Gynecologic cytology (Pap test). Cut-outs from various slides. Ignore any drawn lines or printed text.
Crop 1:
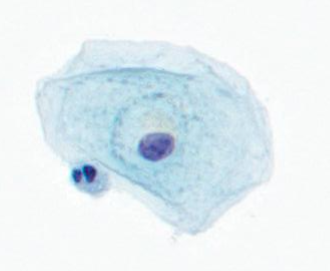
Interpretation: intermediate squamous cell(s).
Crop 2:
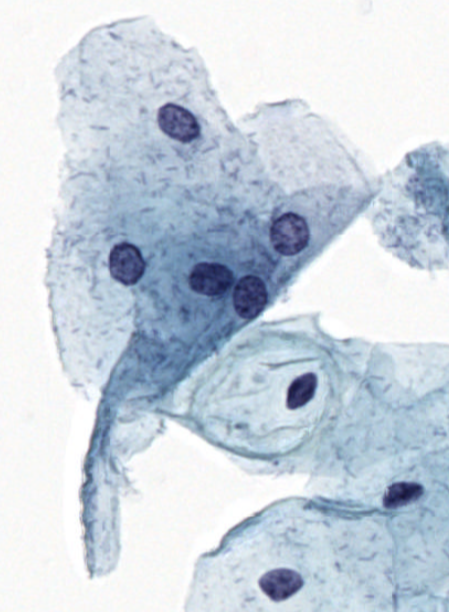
Intermediate squamous cell(s).
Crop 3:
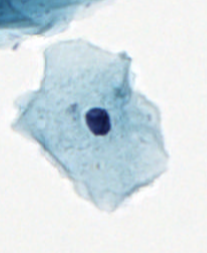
Intermediate squamous cell(s). Category: normal cellular component.
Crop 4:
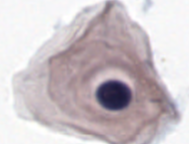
Interpretation: superficial squamous cell(s).
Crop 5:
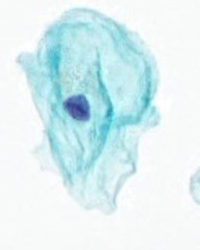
Read as intermediate squamous cell(s).
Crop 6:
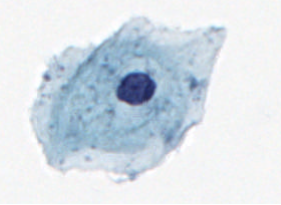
Read as intermediate squamous cell(s).
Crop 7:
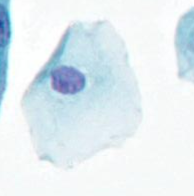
Intermediate squamous cell(s).
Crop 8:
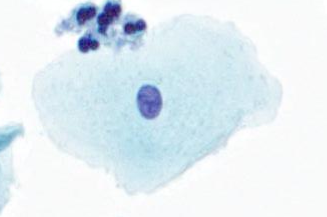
Read as intermediate squamous cell(s).